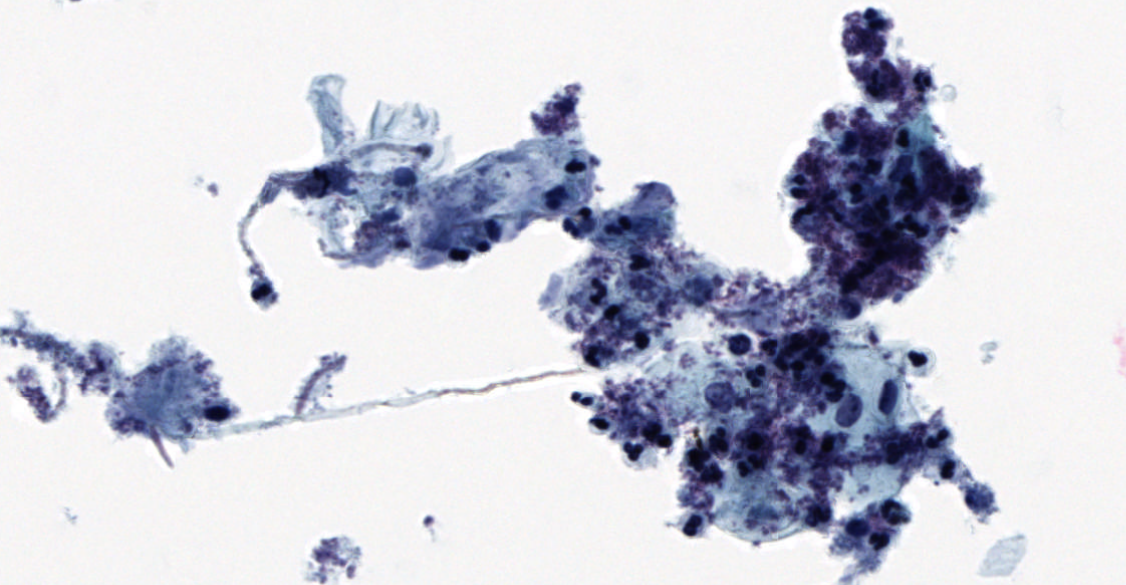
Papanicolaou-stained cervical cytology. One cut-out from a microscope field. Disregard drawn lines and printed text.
The finding here is polymorphonuclear neutrophil(s).